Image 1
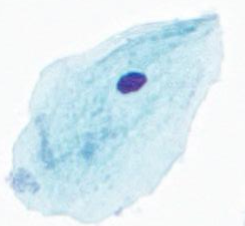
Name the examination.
Papanicolaou-stained cervical cytology.
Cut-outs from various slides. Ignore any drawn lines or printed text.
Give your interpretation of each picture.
Superficial squamous cell(s). Category: normal cellular component.
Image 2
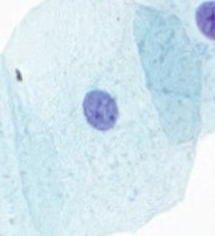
The finding here is intermediate squamous cell(s).
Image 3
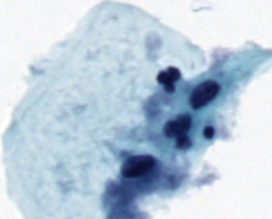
Seen here: superficial squamous cell(s) (category: normal cellular component).
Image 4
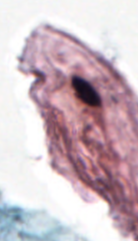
The finding here is superficial squamous cell(s).
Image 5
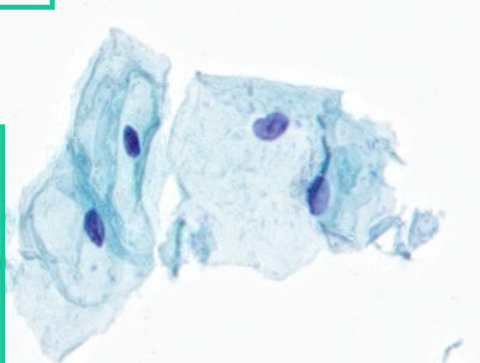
Seen here: intermediate squamous cell(s) (category: normal cellular component).
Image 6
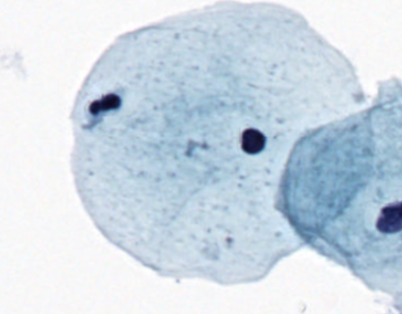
This shows superficial squamous cell(s).
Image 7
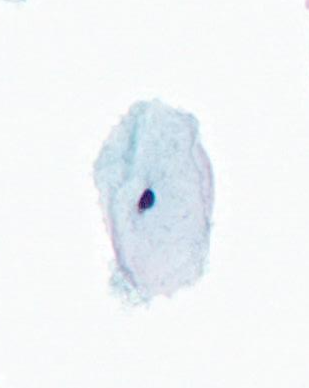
This shows superficial squamous cell(s).
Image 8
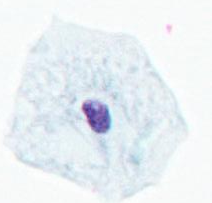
Intermediate squamous cell(s).